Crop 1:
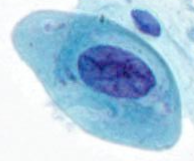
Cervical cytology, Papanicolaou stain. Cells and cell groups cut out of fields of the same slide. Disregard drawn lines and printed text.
This shows low-grade squamous intraepithelial lesion (LSIL).
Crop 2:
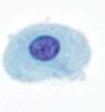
This shows parabasal cell(s).
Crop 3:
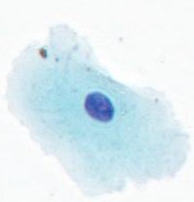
Read as intermediate squamous cell(s).
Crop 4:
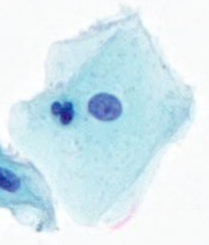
The finding here is intermediate squamous cell(s).
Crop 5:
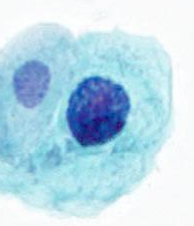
Interpretation: low-grade squamous intraepithelial lesion (LSIL).
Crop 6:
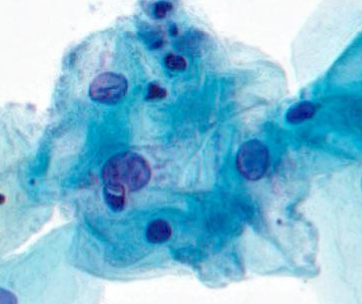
Read as atypical squamous cells of undetermined significance (ASC-US).
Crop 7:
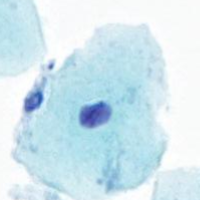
This shows intermediate squamous cell(s).
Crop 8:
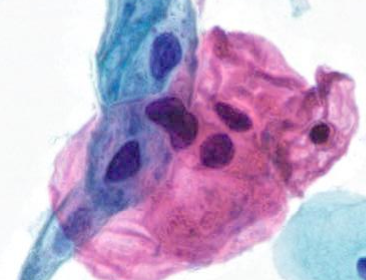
Interpretation: low-grade squamous intraepithelial lesion (LSIL).